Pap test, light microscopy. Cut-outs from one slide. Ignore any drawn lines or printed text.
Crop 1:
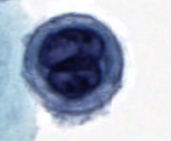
High-grade squamous intraepithelial lesion (HSIL). Category: epithelial cell abnormality, squamous.
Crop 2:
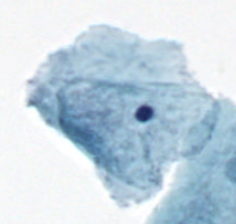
Superficial squamous cell(s).
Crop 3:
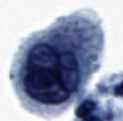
Interpretation: histiocyte(s).
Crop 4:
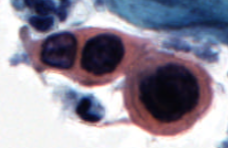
Seen here: high-grade squamous intraepithelial lesion (HSIL) (category: epithelial cell abnormality, squamous).